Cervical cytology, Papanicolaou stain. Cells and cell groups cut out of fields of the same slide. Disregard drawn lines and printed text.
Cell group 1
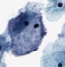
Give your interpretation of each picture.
The finding here is shift in flora suggestive of bacterial vaginosis.
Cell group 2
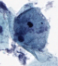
This shows shift in flora suggestive of bacterial vaginosis.
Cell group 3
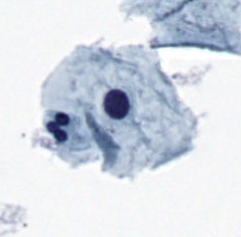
Interpretation: intermediate squamous cell(s).